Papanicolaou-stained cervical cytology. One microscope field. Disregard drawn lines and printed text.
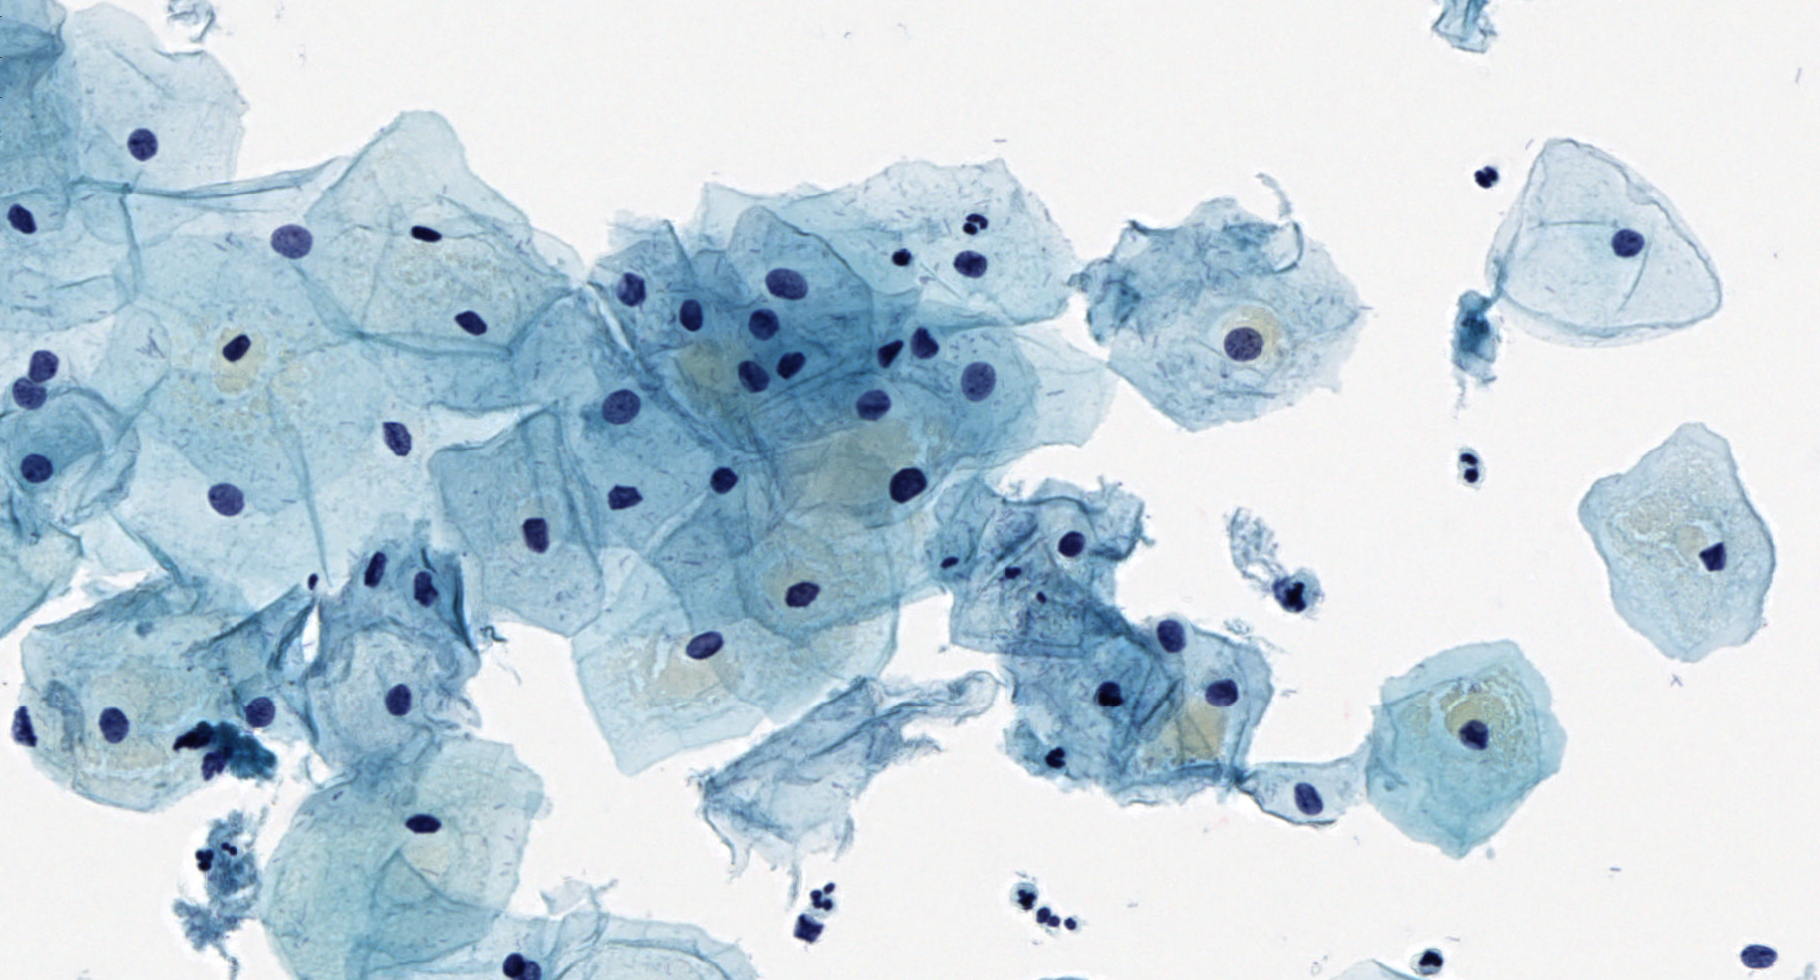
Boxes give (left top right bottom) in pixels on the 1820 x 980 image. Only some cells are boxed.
- (230 715 603 980): superficial squamous cell(s)
- (1073 165 1441 449): intermediate squamous cell(s)
- (1355 602 1612 878): intermediate squamous cell(s)
- (1732 930 1789 980): lymphocyte(s)